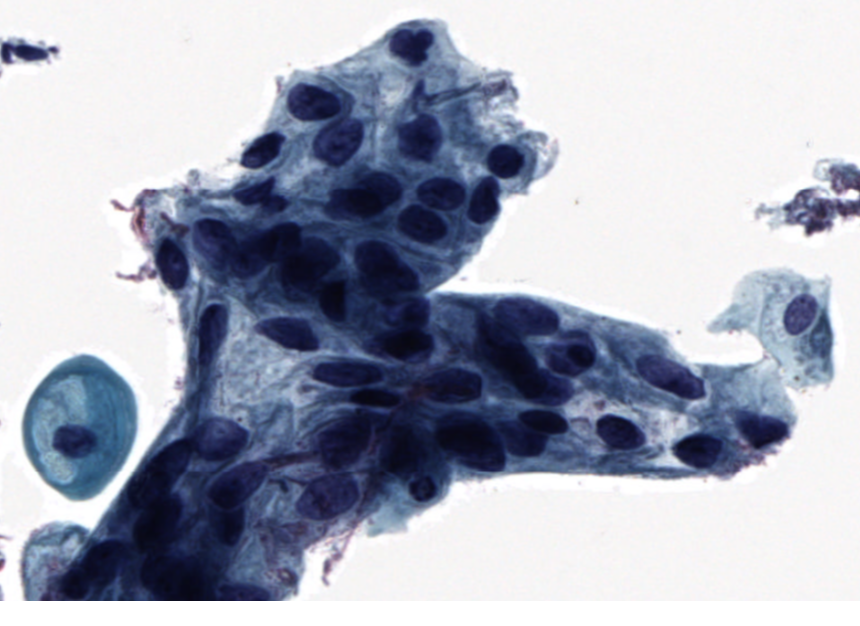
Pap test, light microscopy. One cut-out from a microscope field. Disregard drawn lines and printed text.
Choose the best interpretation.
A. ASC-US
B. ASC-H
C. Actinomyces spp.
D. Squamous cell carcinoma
B. ASC-H